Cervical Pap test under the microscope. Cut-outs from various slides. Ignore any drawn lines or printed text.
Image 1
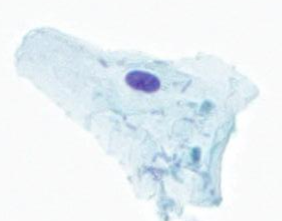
This shows intermediate squamous cell(s).
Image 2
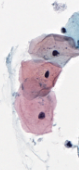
Superficial squamous cell(s). Category: normal cellular component.
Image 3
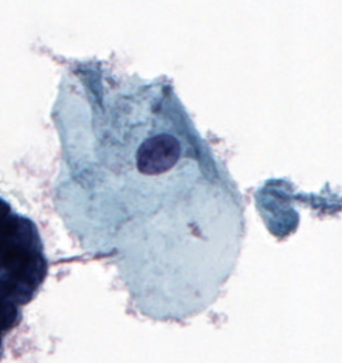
Interpretation: intermediate squamous cell(s).
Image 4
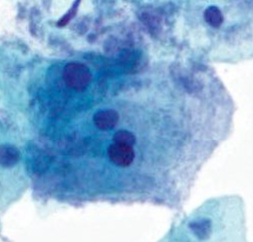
Gardnerella vaginalis (shift in flora suggestive of bacterial vaginosis). Category: organism.
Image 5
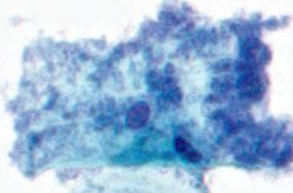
Interpretation: Gardnerella vaginalis (shift in flora suggestive of bacterial vaginosis).
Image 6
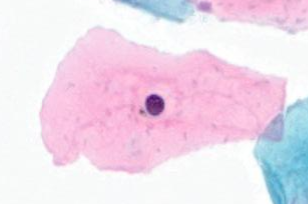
The finding here is superficial squamous cell(s).
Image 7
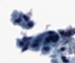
Squamous metaplasia. Category: non-neoplastic finding.
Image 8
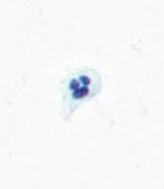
The finding here is neutrophil(s).